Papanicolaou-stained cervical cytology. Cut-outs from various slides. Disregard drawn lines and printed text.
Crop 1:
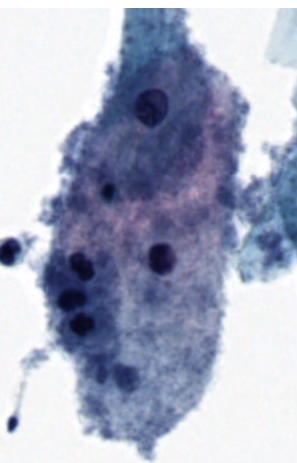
Finding: Gardnerella vaginalis (shift in flora suggestive of bacterial vaginosis)
Category: organism
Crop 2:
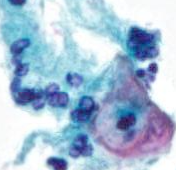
Finding: polymorphonuclear neutrophil(s)